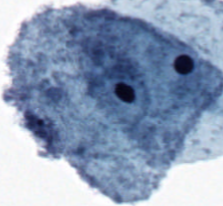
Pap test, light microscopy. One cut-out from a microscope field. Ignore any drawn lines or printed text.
Interpretation: Gardnerella vaginalis.